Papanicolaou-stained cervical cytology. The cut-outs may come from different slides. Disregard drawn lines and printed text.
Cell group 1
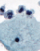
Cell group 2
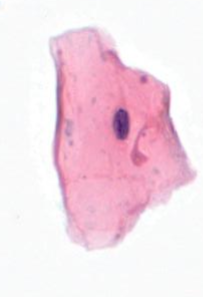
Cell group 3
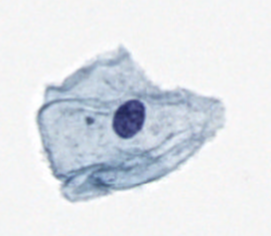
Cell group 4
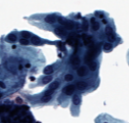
Cell group 1: intermediate squamous cell(s)
Cell group 2: superficial squamous cell(s)
Cell group 3: intermediate squamous cell(s)
Cell group 4: endocervical cell(s)